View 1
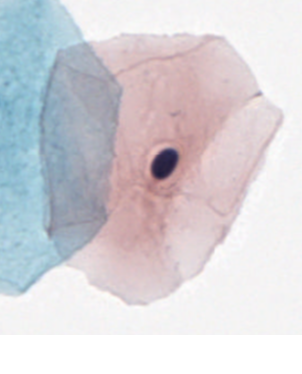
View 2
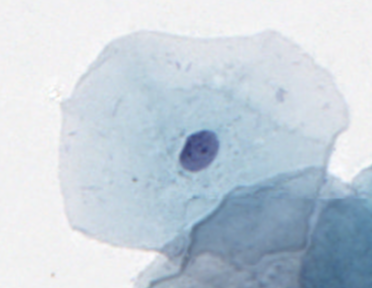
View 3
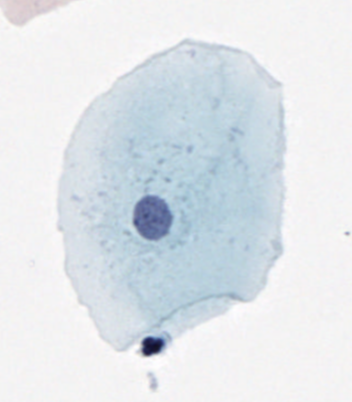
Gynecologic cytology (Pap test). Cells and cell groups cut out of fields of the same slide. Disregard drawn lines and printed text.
View 1: superficial squamous cell(s)
View 2: intermediate squamous cell(s)
View 3: intermediate squamous cell(s)